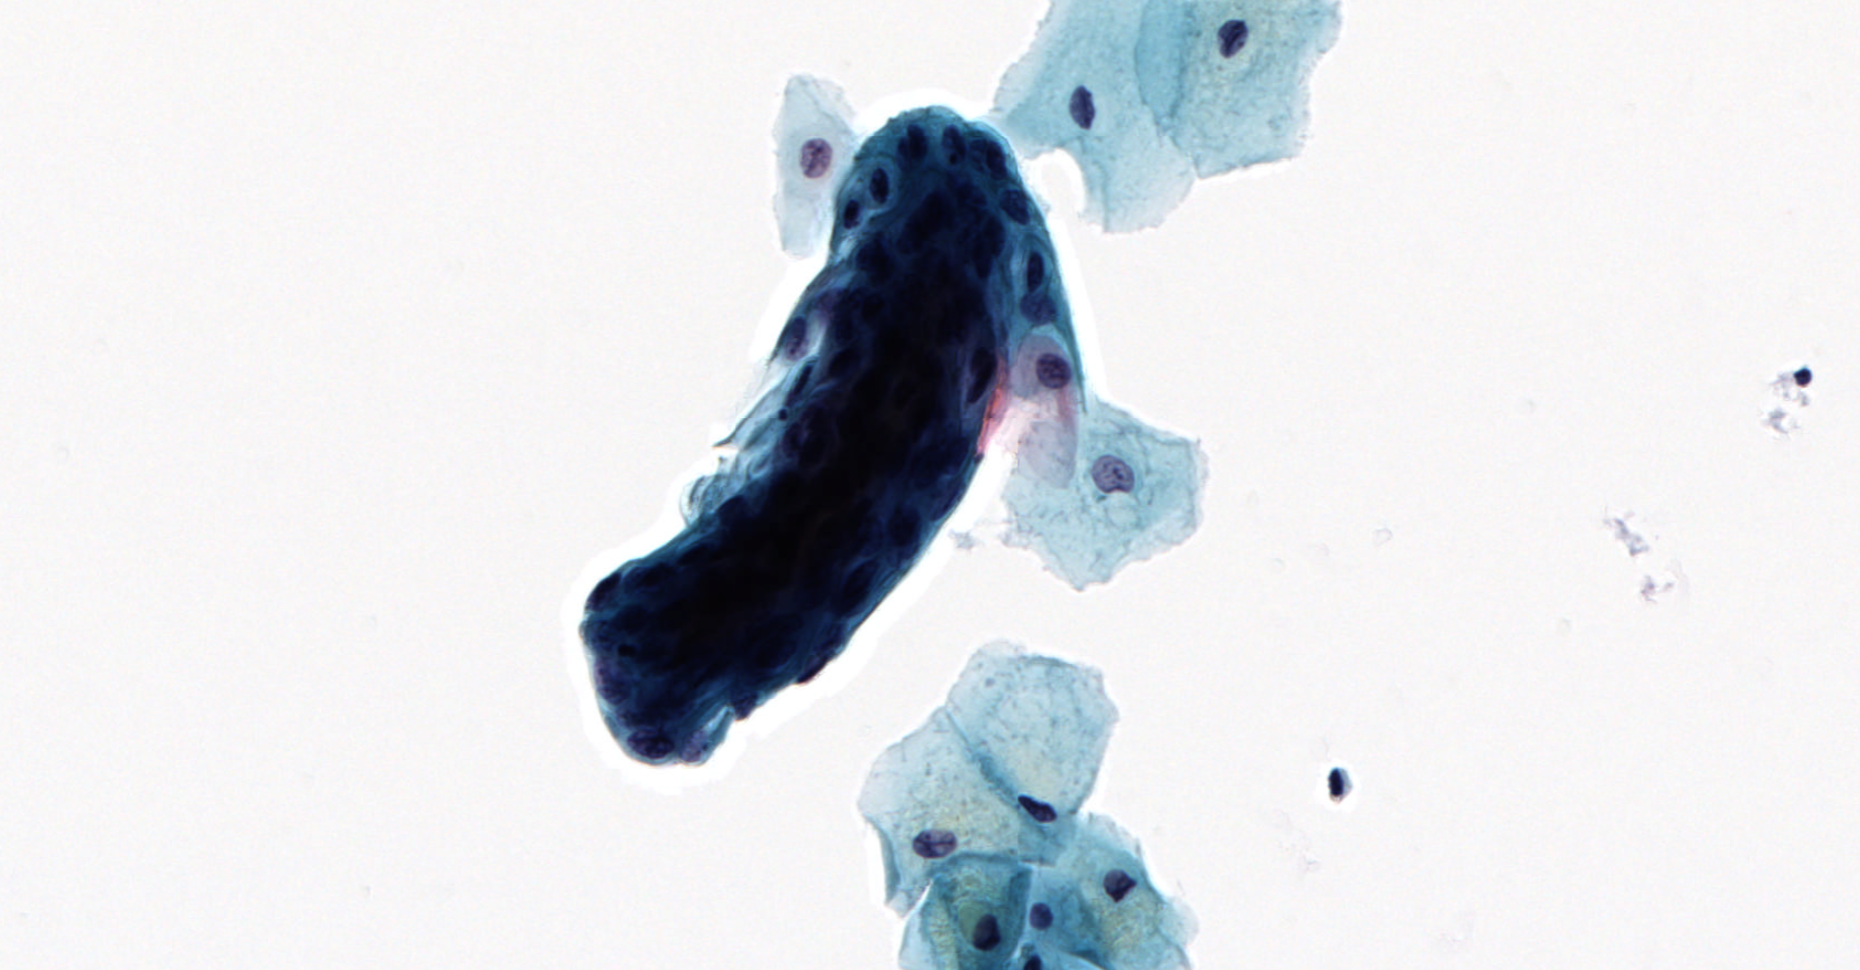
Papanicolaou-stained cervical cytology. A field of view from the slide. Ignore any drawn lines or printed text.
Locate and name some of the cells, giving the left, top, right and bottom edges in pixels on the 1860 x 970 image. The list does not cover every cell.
1. ASC-H: left=497, top=73, right=1215, bottom=800
2. Intermediate squamous cell(s): left=699, top=51, right=889, bottom=263
3. Intermediate squamous cell(s): left=988, top=362, right=1206, bottom=589